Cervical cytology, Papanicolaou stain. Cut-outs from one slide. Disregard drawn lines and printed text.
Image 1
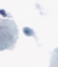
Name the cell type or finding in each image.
Trichomonas vaginalis. Category: organism.
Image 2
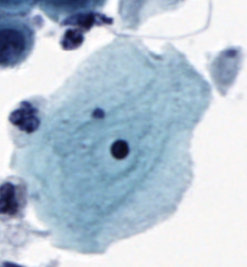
Read as superficial squamous cell(s).
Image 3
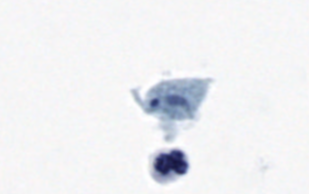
Trichomonas vaginalis.
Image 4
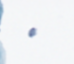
The finding here is Trichomonas vaginalis.